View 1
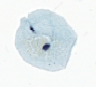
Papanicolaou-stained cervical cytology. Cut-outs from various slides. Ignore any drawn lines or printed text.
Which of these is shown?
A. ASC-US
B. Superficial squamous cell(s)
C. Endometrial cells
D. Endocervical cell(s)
B. Superficial squamous cell(s)
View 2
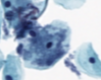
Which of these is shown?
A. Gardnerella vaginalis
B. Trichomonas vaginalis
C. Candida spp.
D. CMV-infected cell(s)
A. Gardnerella vaginalis
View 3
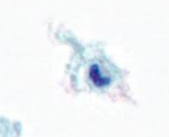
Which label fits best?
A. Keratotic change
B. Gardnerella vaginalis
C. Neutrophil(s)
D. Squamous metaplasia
C. Neutrophil(s)